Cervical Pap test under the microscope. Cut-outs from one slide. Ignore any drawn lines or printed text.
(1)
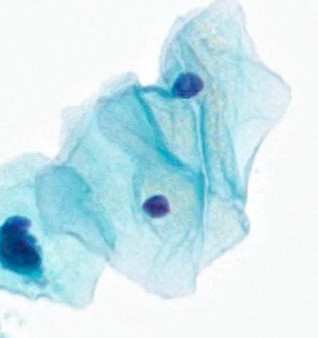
This shows intermediate squamous cell(s).
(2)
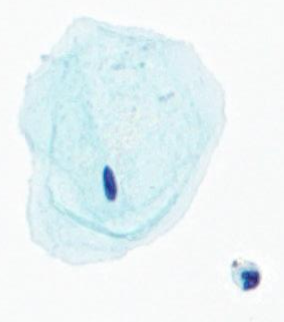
Seen here: superficial squamous cell(s) (category: normal cellular component).
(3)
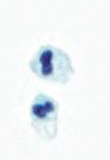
Interpretation: polymorphonuclear neutrophil(s).
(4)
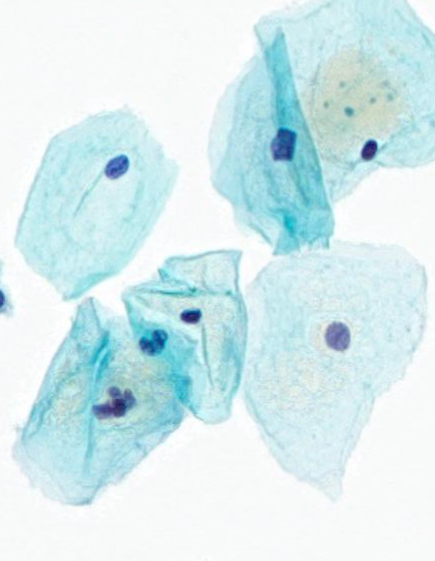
This shows intermediate squamous cell(s).